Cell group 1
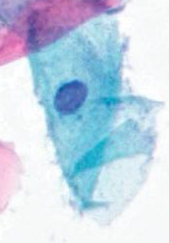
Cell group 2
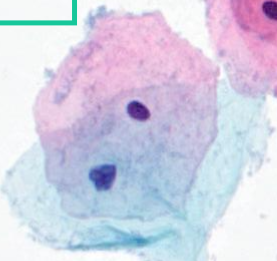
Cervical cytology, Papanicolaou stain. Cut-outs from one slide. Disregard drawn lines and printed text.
Cell group 1: intermediate squamous cell(s)
Cell group 2: superficial squamous cell(s)